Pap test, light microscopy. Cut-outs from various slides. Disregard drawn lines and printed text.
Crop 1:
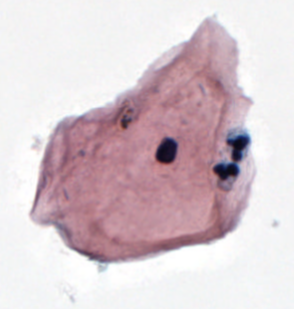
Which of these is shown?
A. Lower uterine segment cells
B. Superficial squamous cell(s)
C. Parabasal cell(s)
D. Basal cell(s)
B. Superficial squamous cell(s)
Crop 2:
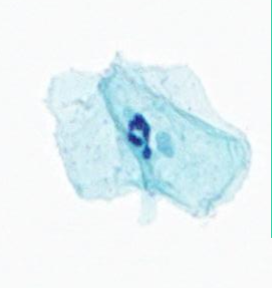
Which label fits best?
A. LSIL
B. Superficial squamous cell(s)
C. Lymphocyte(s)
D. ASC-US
B. Superficial squamous cell(s)